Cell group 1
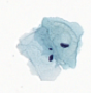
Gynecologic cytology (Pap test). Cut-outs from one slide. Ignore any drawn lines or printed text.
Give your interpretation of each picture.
Intermediate squamous cell(s). Category: normal cellular component.
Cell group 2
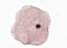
Interpretation: superficial squamous cell(s).
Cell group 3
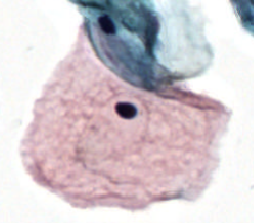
Read as superficial squamous cell(s).
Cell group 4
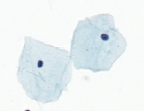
Interpretation: intermediate squamous cell(s).
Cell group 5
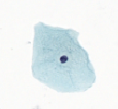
The finding here is superficial squamous cell(s).
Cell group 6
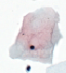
The finding here is superficial squamous cell(s).